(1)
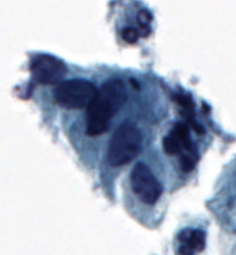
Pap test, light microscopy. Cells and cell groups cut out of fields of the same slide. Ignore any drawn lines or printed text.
Finding: endocervical cell(s)
Category: normal cellular component
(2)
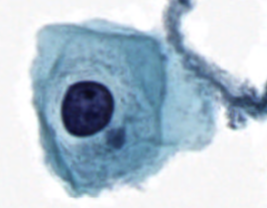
Finding: ASC-US
Category: epithelial cell abnormality, squamous
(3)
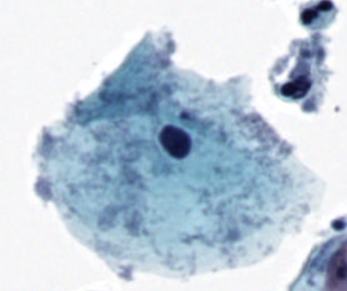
Finding: Gardnerella vaginalis
Category: organism
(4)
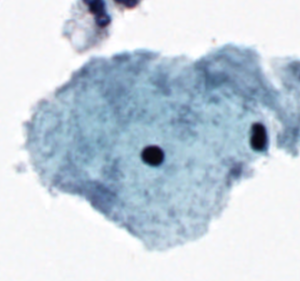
Finding: superficial squamous cell(s)
Category: normal cellular component
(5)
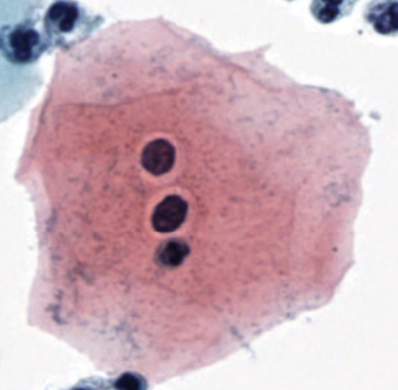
Finding: superficial squamous cell(s)
Category: normal cellular component